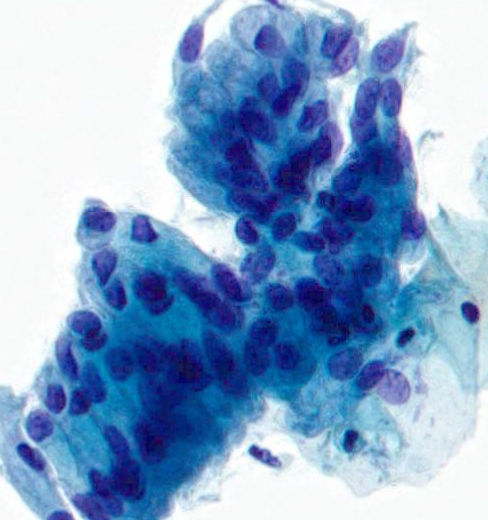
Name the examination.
Cervical cytology, Papanicolaou stain.
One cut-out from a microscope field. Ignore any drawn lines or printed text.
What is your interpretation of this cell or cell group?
Endocervical glandular cell(s).